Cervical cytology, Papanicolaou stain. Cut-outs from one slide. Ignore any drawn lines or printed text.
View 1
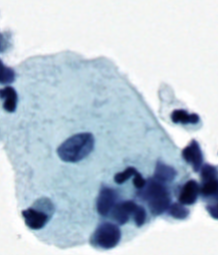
This shows intermediate squamous cell(s).
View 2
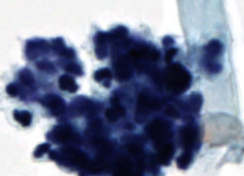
Neutrophil(s).
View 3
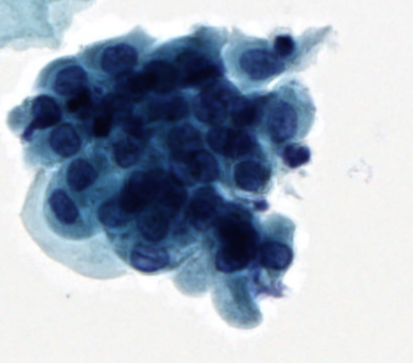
Read as squamous metaplasia.
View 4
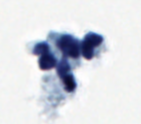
Neutrophil(s).
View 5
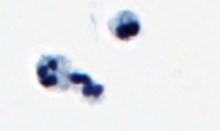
Read as neutrophil(s).
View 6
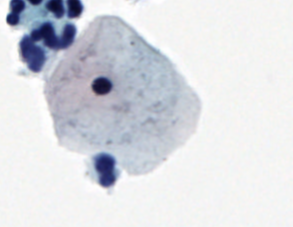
Interpretation: superficial squamous cell(s).